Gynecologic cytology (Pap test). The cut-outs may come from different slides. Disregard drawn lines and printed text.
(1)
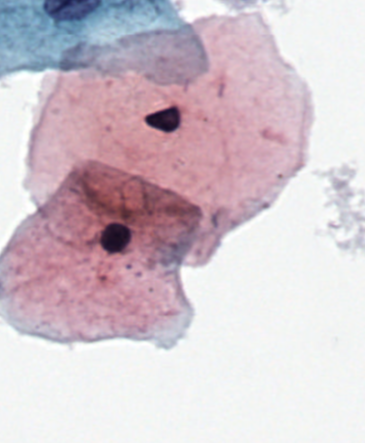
Finding: superficial squamous cell(s)
Category: normal cellular component
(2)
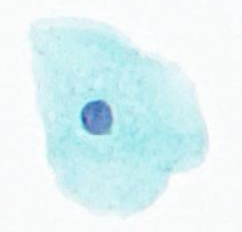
Finding: intermediate squamous cell(s)
Category: normal cellular component
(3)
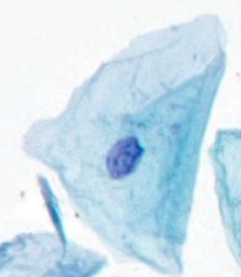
Finding: intermediate squamous cell(s)
Category: normal cellular component